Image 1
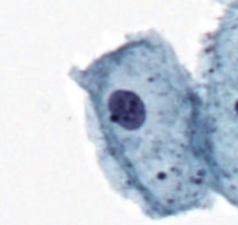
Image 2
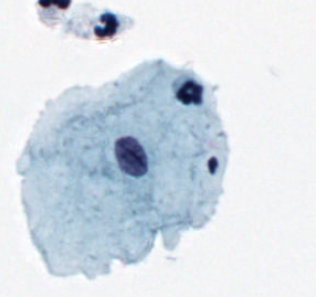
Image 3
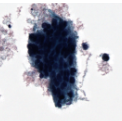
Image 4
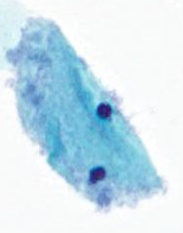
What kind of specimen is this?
Cervical Pap test under the microscope.
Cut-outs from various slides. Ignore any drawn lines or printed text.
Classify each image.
Image 1: intermediate squamous cell(s)
Image 2: intermediate squamous cell(s)
Image 3: atypical glandular cells, not otherwise specified (AGC-NOS)
Image 4: shift in flora suggestive of bacterial vaginosis